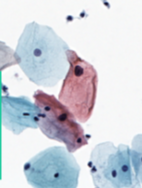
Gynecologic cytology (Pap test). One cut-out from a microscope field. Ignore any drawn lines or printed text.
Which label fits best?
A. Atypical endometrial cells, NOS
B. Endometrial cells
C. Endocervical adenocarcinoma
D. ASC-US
D. ASC-US